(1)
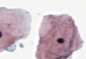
Papanicolaou-stained cervical cytology.
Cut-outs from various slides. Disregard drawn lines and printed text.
The finding here is superficial squamous cell(s).
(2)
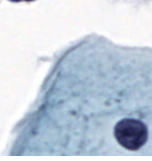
Read as intermediate squamous cell(s).
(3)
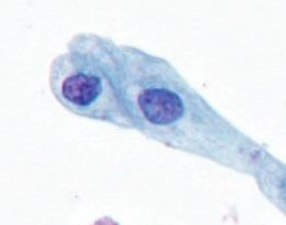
This shows atypical squamous cells, cannot exclude HSIL (ASC-H).
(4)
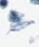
Seen here: Trichomonas vaginalis (category: organism).
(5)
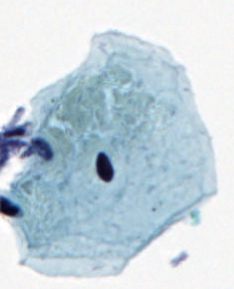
This shows superficial squamous cell(s).